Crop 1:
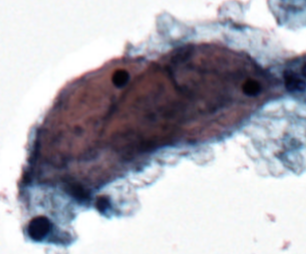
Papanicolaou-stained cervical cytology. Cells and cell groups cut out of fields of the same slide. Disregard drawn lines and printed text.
Finding: superficial squamous cell(s)
Category: normal cellular component
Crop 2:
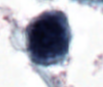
Finding: basal cell(s)
Category: normal cellular component
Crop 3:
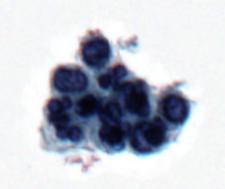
Finding: polymorphonuclear neutrophil(s)
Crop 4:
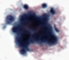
Finding: endometrial adenocarcinoma
Category: epithelial cell abnormality, glandular
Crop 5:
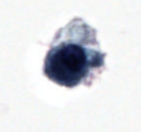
Finding: basal cell(s)
Category: normal cellular component
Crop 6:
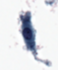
Finding: squamous cell(s) with repair
Category: non-neoplastic finding
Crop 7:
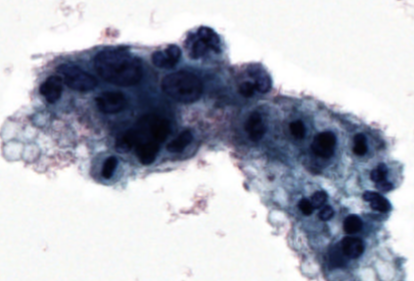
Finding: squamous cell(s) with repair
Category: non-neoplastic finding
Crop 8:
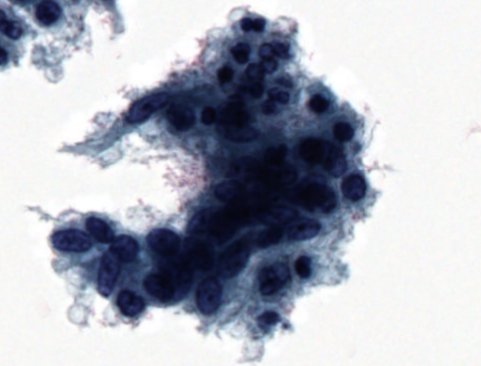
Finding: atypical endometrial cells, NOS
Category: epithelial cell abnormality, glandular